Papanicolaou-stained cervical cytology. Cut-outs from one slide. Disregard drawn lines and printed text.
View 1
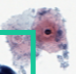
{"finding": "Gardnerella vaginalis", "category": "organism"}
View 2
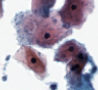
{"finding": "Gardnerella vaginalis", "category": "organism"}
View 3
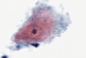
{"finding": "Gardnerella vaginalis", "category": "organism"}